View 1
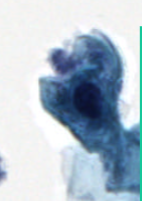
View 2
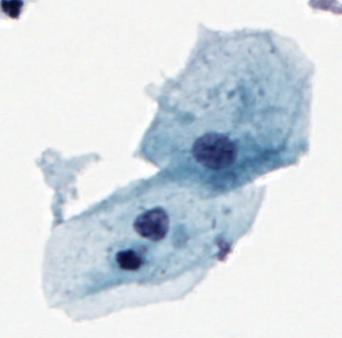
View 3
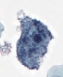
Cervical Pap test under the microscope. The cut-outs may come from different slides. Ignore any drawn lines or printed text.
View 1: intermediate squamous cell(s)
View 2: intermediate squamous cell(s)
View 3: Gardnerella vaginalis